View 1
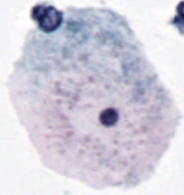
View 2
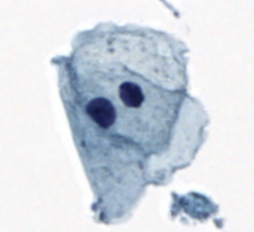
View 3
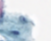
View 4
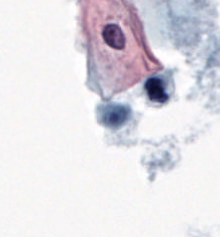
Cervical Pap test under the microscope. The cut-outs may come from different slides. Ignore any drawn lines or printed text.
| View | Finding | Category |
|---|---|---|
| 1 | superficial squamous cell(s) | normal cellular component |
| 2 | intermediate squamous cell(s) | normal cellular component |
| 3 | Trichomonas vaginalis | organism |
| 4 | Trichomonas vaginalis | organism |